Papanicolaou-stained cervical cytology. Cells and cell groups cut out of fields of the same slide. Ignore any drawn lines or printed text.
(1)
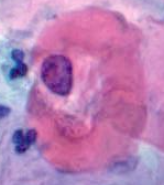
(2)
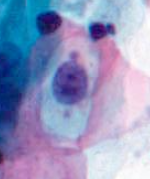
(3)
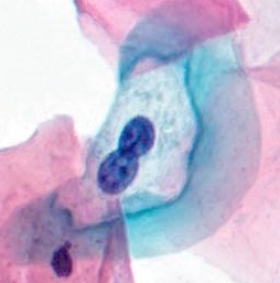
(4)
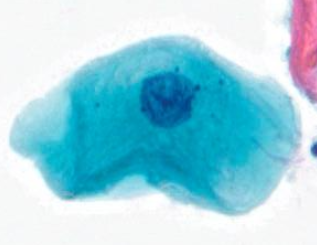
Image 1: low-grade squamous intraepithelial lesion (LSIL)
Image 2: low-grade squamous intraepithelial lesion (LSIL)
Image 3: low-grade squamous intraepithelial lesion (LSIL)
Image 4: intermediate squamous cell(s)